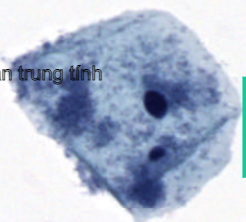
Cervical cytology, Papanicolaou stain.
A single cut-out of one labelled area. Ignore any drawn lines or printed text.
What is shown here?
Interpretation: Gardnerella vaginalis.